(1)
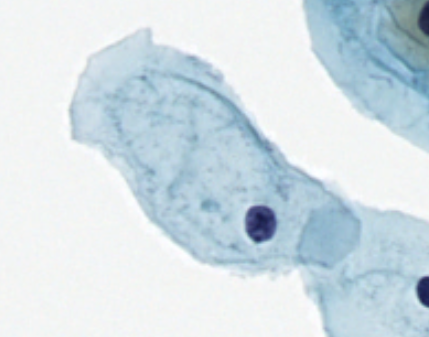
Gynecologic cytology (Pap test).
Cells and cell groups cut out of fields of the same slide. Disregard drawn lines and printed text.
The finding here is intermediate squamous cell(s).
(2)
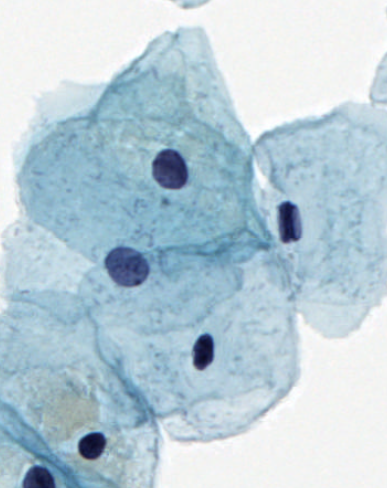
Seen here: intermediate squamous cell(s) (category: normal cellular component).
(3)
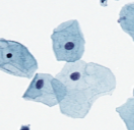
Intermediate squamous cell(s).
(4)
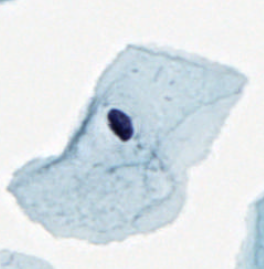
Seen here: superficial squamous cell(s) (category: normal cellular component).
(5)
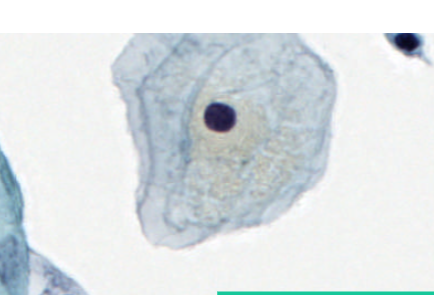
Superficial squamous cell(s).